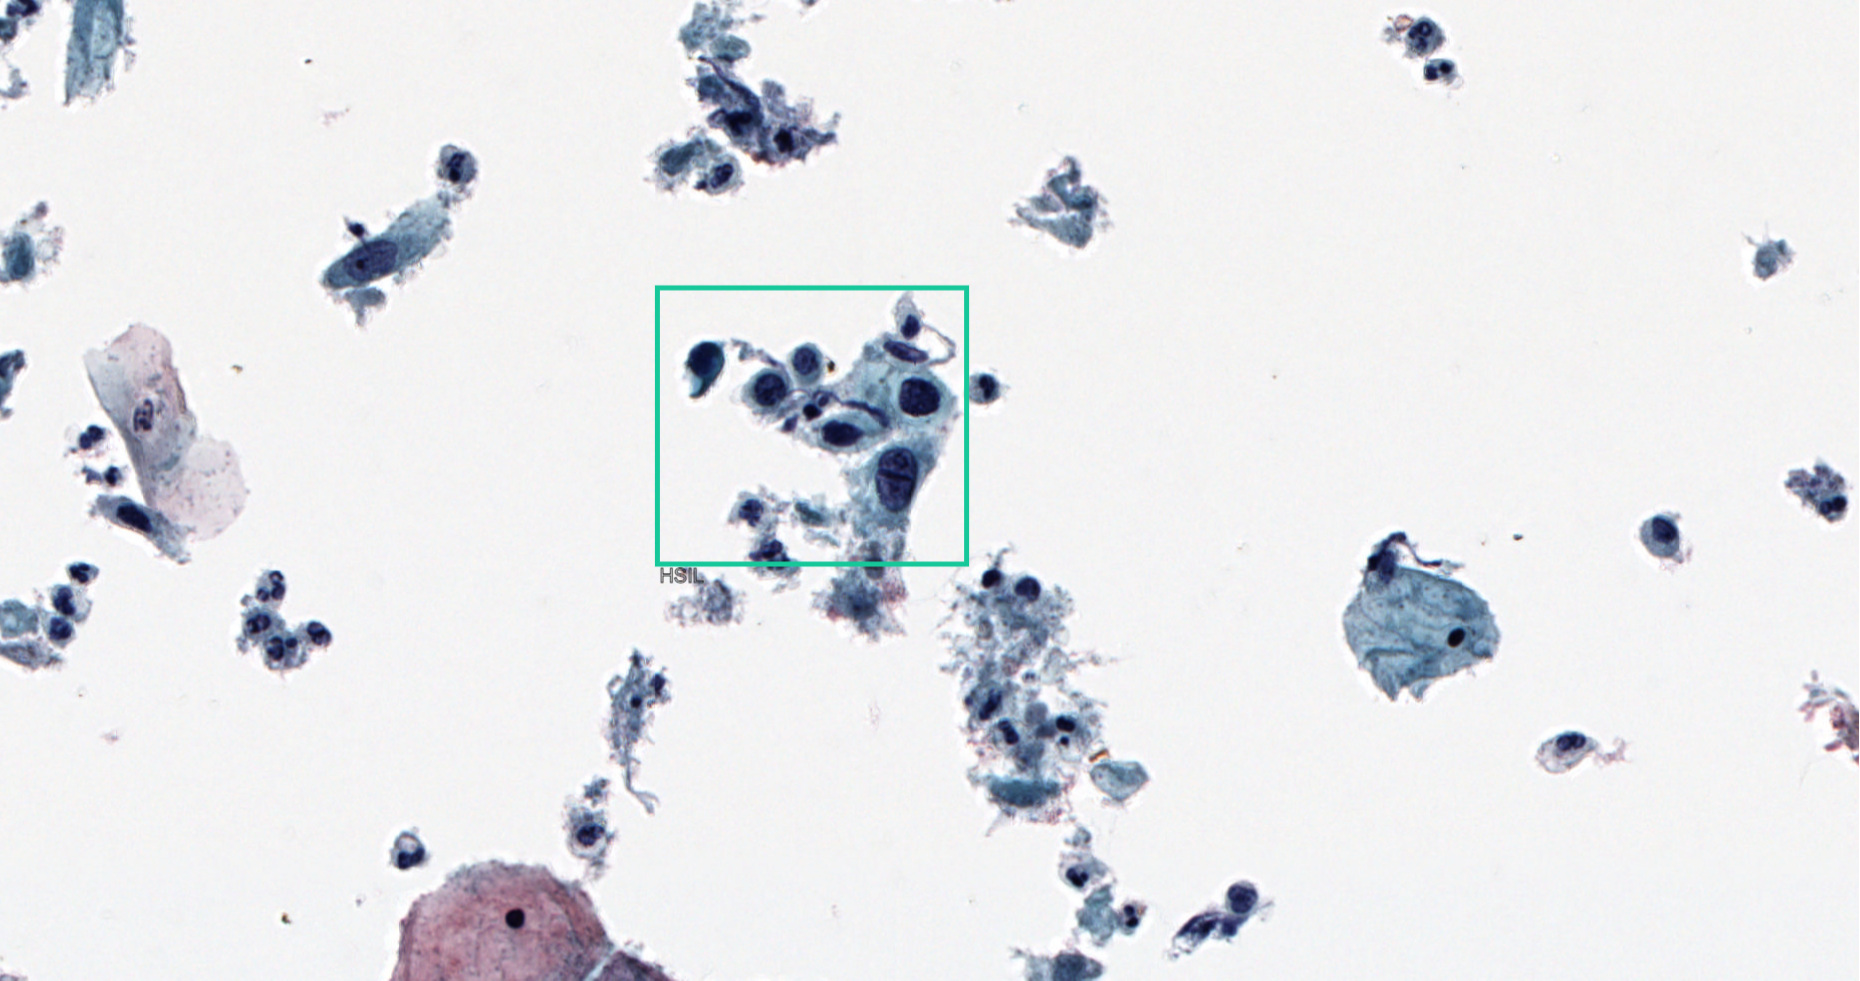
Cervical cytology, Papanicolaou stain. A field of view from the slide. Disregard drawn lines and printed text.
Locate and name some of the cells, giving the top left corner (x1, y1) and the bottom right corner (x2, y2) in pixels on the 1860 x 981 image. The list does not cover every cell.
1. Superficial squamous cell(s): x1=359, y1=816, x2=667, y2=981
2. Intermediate squamous cell(s): x1=1315, y1=513, x2=1543, y2=729